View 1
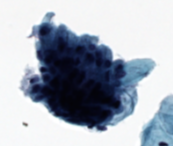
Papanicolaou-stained cervical cytology.
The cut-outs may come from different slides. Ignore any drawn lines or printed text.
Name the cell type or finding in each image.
This shows endocervical glandular cell(s).
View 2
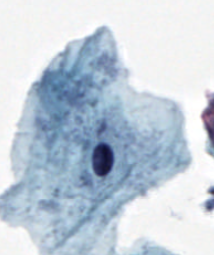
Interpretation: intermediate squamous cell(s).
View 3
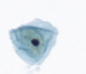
The finding here is intermediate squamous cell(s).
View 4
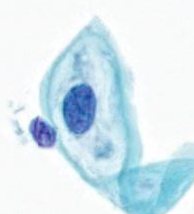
Low-grade squamous intraepithelial lesion (LSIL).